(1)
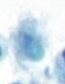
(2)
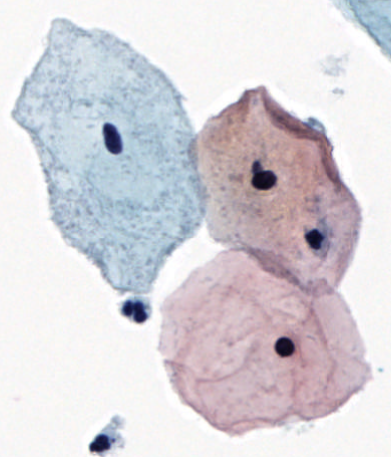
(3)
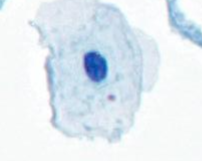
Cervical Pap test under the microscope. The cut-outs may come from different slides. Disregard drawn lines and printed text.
Image 1: Trichomonas vaginalis
Image 2: superficial squamous cell(s)
Image 3: intermediate squamous cell(s)